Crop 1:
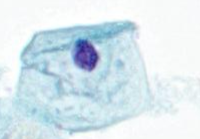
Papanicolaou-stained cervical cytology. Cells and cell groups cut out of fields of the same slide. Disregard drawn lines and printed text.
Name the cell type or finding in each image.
Seen here: intermediate squamous cell(s) (category: normal cellular component).
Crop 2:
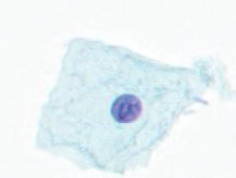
Intermediate squamous cell(s). Category: normal cellular component.
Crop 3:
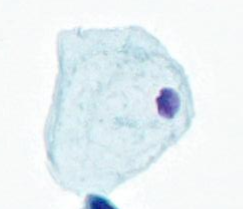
Seen here: superficial squamous cell(s) (category: normal cellular component).
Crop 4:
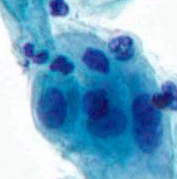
Seen here: atypical glandular cells, NOS (category: epithelial cell abnormality, glandular).
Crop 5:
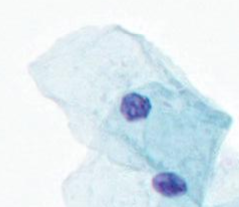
Intermediate squamous cell(s).
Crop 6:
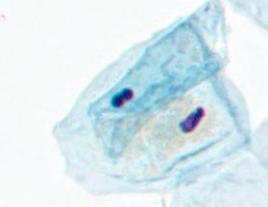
Read as superficial squamous cell(s).